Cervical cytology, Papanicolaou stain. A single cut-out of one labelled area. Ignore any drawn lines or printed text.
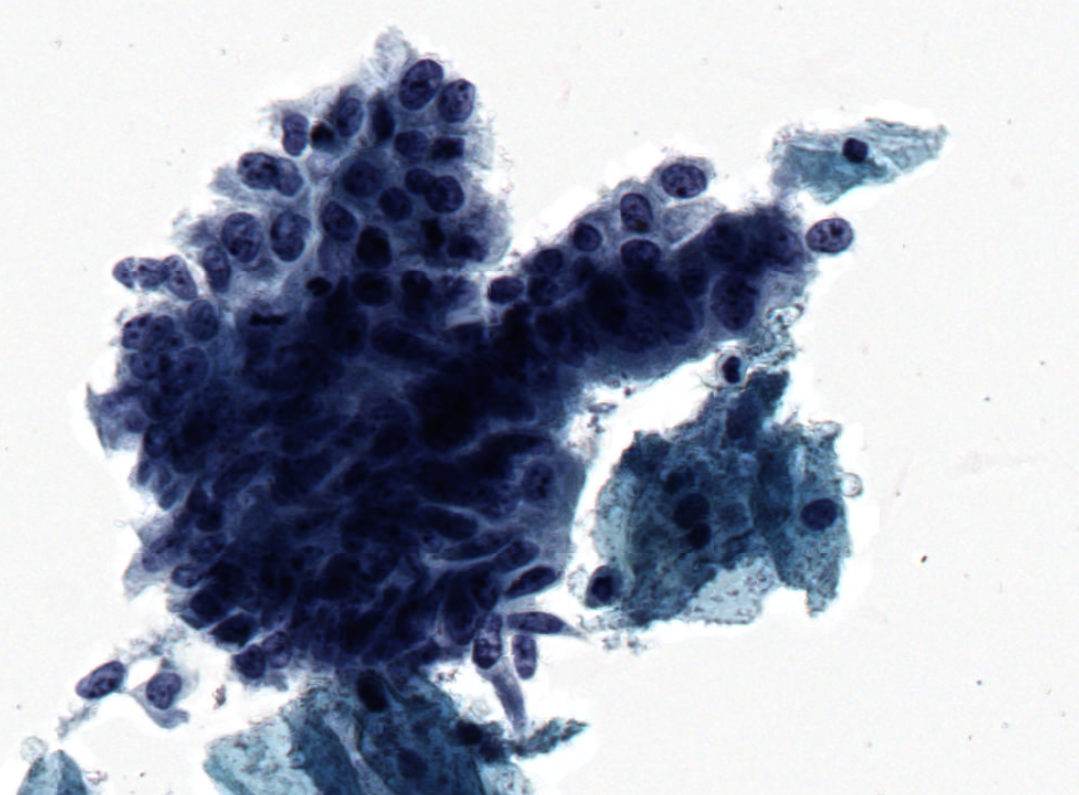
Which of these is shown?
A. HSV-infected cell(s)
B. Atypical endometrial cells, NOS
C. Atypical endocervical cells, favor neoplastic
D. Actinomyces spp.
C. Atypical endocervical cells, favor neoplastic